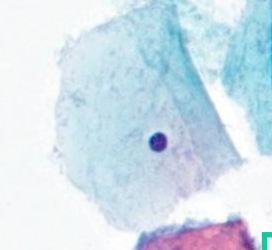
Cervical Pap test under the microscope.
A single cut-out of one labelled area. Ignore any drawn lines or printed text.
Interpretation: superficial squamous cell(s).